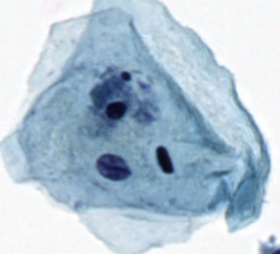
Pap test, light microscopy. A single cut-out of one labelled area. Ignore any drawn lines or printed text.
Intermediate squamous cell(s). Category: normal cellular component.